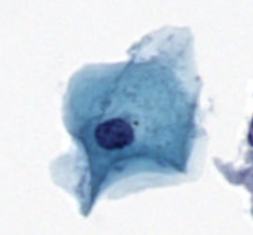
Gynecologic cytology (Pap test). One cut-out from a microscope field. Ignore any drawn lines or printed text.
The finding here is intermediate squamous cell(s).